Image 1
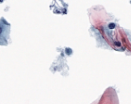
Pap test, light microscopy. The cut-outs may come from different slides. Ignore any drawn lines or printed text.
The finding here is Trichomonas vaginalis.
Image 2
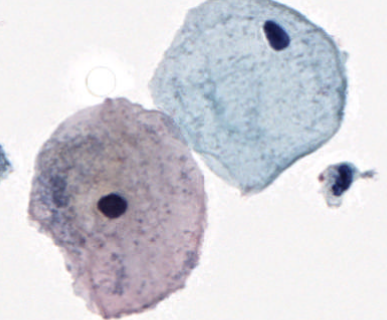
Read as superficial squamous cell(s).
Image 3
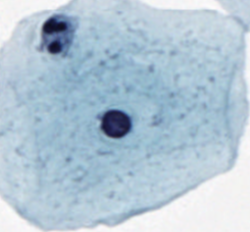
Seen here: superficial squamous cell(s) (category: normal cellular component).
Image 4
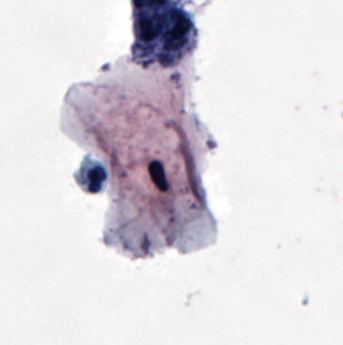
Read as superficial squamous cell(s).
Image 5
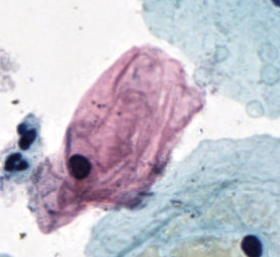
Superficial squamous cell(s).
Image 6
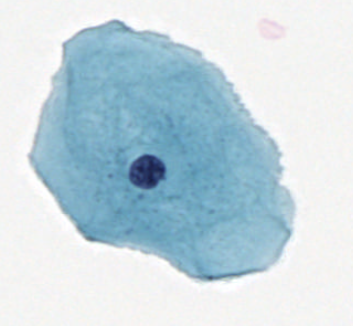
This shows intermediate squamous cell(s).